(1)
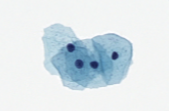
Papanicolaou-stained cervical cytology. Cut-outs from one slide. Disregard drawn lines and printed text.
Intermediate squamous cell(s).
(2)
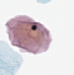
Read as superficial squamous cell(s).
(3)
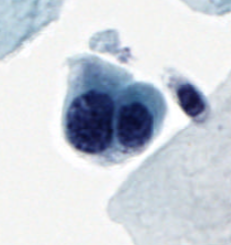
Read as atypical squamous cells, cannot exclude HSIL (ASC-H).
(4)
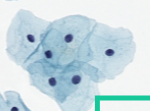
Interpretation: intermediate squamous cell(s).
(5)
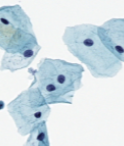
This shows intermediate squamous cell(s).
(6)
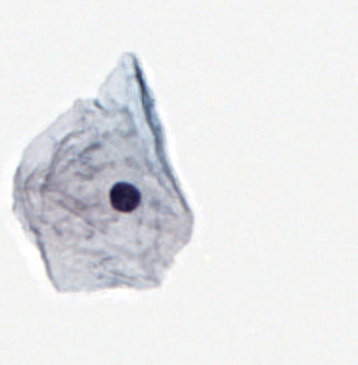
Superficial squamous cell(s).
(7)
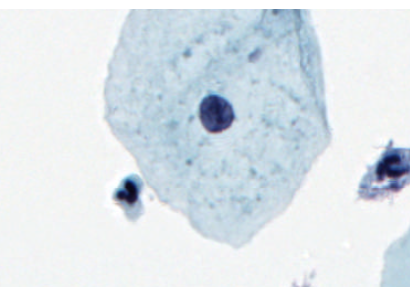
The finding here is intermediate squamous cell(s).
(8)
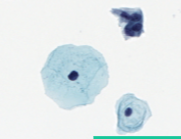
Intermediate squamous cell(s).